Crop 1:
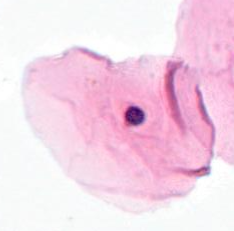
Cervical cytology, Papanicolaou stain.
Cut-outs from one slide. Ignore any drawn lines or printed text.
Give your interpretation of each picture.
Superficial squamous cell(s). Category: normal cellular component.
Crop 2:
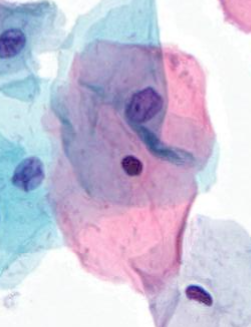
Superficial squamous cell(s).
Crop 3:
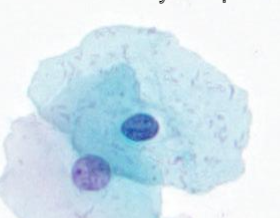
This shows intermediate squamous cell(s).
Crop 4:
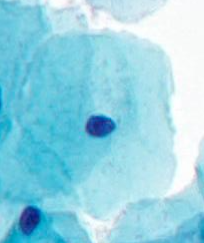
This shows intermediate squamous cell(s).
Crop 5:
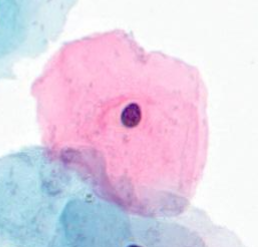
Read as superficial squamous cell(s).
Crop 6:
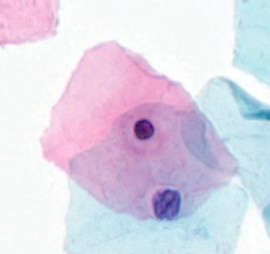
Read as superficial squamous cell(s).